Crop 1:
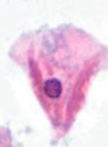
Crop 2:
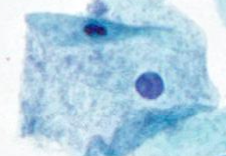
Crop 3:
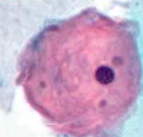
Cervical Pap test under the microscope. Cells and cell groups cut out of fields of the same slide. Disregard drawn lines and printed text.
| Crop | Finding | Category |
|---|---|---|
| 1 | intermediate squamous cell(s) | normal cellular component |
| 2 | Gardnerella vaginalis | organism |
| 3 | superficial squamous cell(s) | normal cellular component |